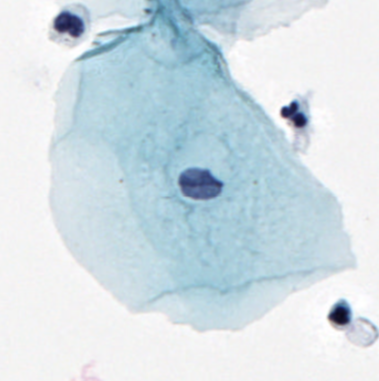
Cervical Pap test under the microscope.
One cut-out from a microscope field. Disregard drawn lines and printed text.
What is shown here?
Seen here: intermediate squamous cell(s) (category: normal cellular component).